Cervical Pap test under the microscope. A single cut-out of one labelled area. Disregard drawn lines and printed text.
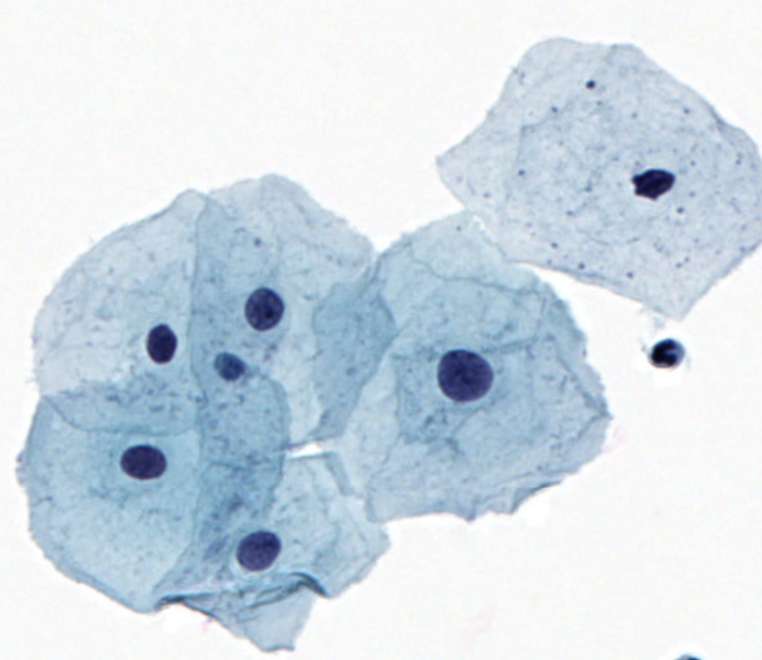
Finding: intermediate squamous cell(s)
Category: normal cellular component